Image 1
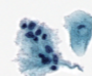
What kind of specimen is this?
Pap test, light microscopy.
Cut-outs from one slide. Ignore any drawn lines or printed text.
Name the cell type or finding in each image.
Endocervical cell(s). Category: normal cellular component.
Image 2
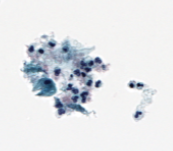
Read as neutrophil(s).
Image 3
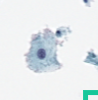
Seen here: intermediate squamous cell(s) (category: normal cellular component).
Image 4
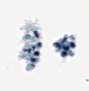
Neutrophil(s).
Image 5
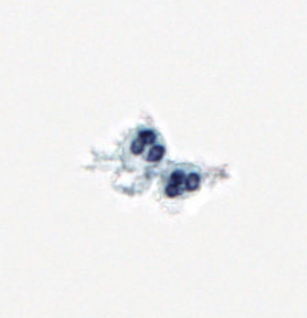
The finding here is neutrophil(s).